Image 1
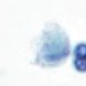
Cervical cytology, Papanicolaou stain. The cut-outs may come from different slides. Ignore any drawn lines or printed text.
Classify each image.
Trichomonas vaginalis. Category: organism.
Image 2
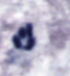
The finding here is neutrophil(s).
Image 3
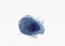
ASC-US.
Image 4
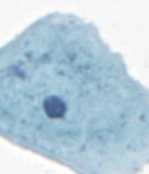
This shows superficial squamous cell(s).